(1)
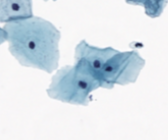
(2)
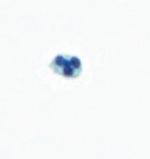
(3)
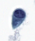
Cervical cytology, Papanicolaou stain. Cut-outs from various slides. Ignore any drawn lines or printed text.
{"image_1": "intermediate squamous cell(s)", "image_2": "neutrophil(s)", "image_3": "LSIL"}